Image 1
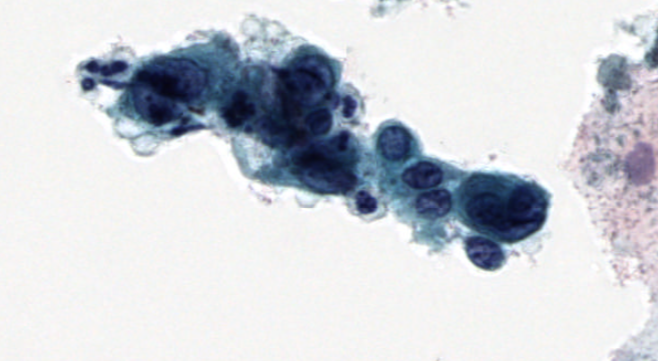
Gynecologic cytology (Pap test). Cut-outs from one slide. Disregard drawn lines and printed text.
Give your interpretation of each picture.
The finding here is HSIL.
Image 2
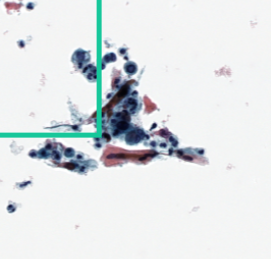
Squamous cell carcinoma.
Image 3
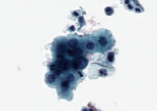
Read as squamous metaplasia.
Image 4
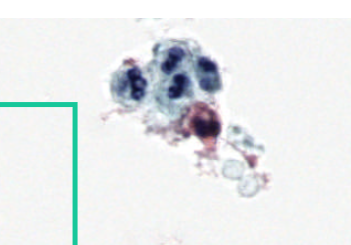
Neutrophil(s).